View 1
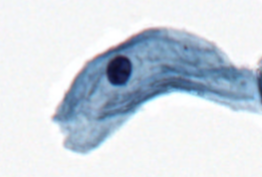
Cervical cytology, Papanicolaou stain.
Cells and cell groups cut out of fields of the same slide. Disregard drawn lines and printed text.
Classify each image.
Interpretation: intermediate squamous cell(s).
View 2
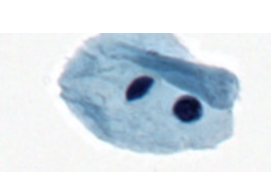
Intermediate squamous cell(s).